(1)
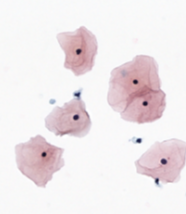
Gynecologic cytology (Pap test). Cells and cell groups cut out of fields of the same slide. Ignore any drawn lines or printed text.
Superficial squamous cell(s). Category: normal cellular component.
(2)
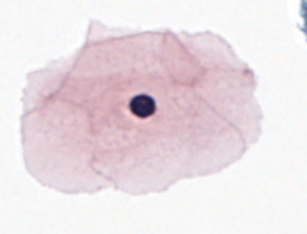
This shows superficial squamous cell(s).
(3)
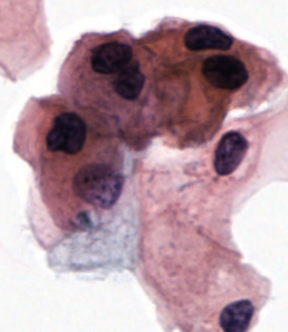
Low-grade squamous intraepithelial lesion (LSIL). Category: epithelial cell abnormality, squamous.
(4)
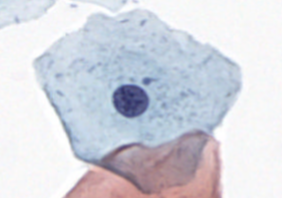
Intermediate squamous cell(s).
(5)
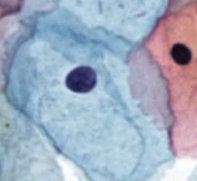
Intermediate squamous cell(s).
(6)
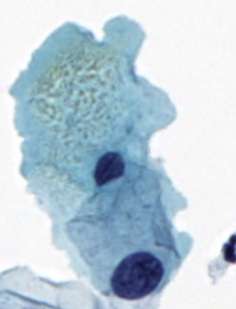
Read as squamous cell(s) with repair.
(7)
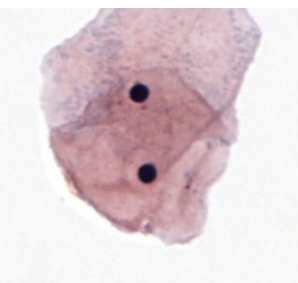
Superficial squamous cell(s).
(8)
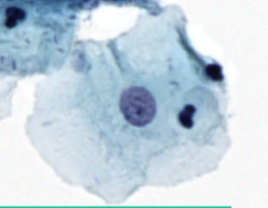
The finding here is intermediate squamous cell(s).